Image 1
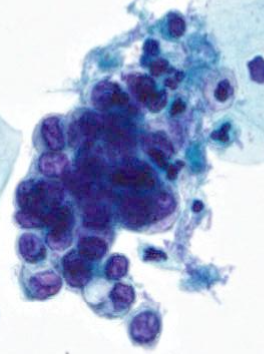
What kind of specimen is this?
Pap test, light microscopy.
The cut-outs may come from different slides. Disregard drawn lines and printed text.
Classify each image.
High-grade squamous intraepithelial lesion (HSIL). Category: epithelial cell abnormality, squamous.
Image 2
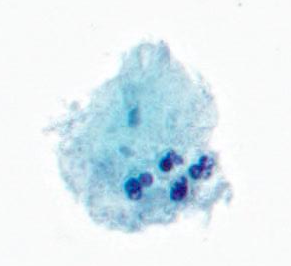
Trichomonas vaginalis.
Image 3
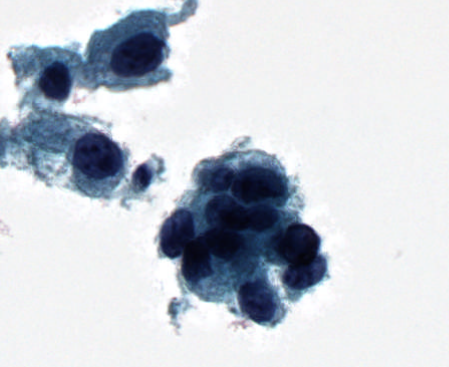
Interpretation: high-grade squamous intraepithelial lesion (HSIL).
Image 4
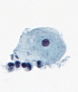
The finding here is superficial squamous cell(s).